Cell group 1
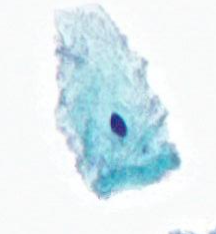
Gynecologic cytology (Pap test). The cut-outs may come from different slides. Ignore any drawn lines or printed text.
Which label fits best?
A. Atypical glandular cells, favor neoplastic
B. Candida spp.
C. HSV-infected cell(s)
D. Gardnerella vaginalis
D. Gardnerella vaginalis
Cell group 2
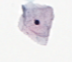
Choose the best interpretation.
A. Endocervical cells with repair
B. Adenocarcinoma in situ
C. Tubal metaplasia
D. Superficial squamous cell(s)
D. Superficial squamous cell(s)